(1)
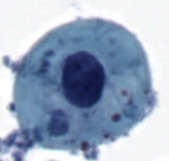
Cervical Pap test under the microscope.
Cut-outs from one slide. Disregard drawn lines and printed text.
Parabasal cell(s). Category: normal cellular component.
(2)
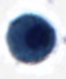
Parabasal cell(s). Category: normal cellular component.
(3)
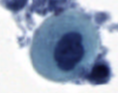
Interpretation: parabasal cell(s).
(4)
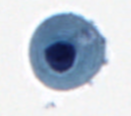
Parabasal cell(s).
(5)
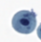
Seen here: parabasal cell(s) (category: normal cellular component).
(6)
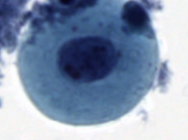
Squamous cell(s) with repair.